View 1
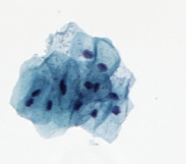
Gynecologic cytology (Pap test).
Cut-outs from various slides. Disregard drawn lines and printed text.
Finding: intermediate squamous cell(s)
Category: normal cellular component
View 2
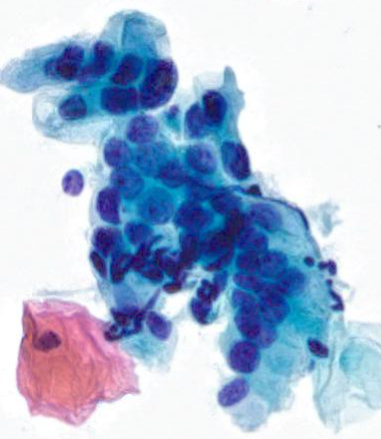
Finding: endocervical cell(s)
Category: normal cellular component